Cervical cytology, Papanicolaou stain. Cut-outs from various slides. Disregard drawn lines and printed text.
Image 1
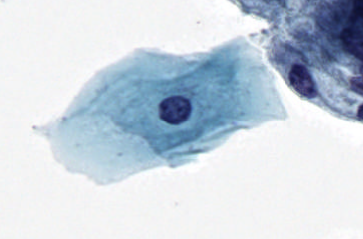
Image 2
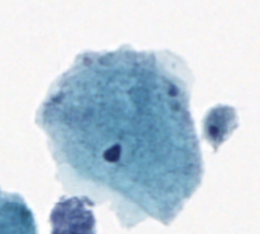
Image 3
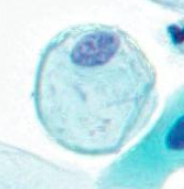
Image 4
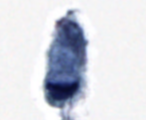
{"image_1": "intermediate squamous cell(s)", "image_2": "superficial squamous cell(s)", "image_3": "squamous metaplasia", "image_4": "endocervical cell(s)"}